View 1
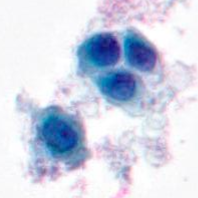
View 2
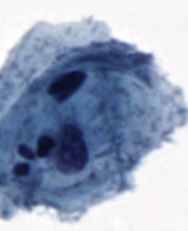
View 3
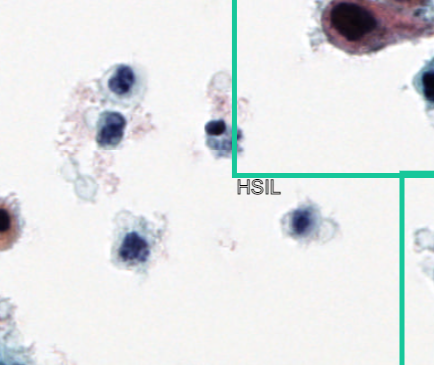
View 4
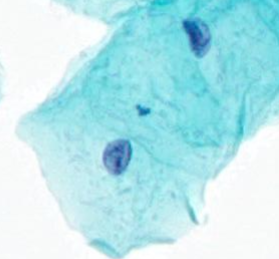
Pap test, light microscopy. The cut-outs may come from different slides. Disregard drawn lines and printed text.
View 1: HSIL
View 2: superficial squamous cell(s)
View 3: polymorphonuclear neutrophil(s)
View 4: intermediate squamous cell(s)